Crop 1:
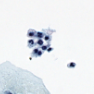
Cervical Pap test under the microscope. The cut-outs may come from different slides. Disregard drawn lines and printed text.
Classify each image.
Read as polymorphonuclear neutrophil(s).
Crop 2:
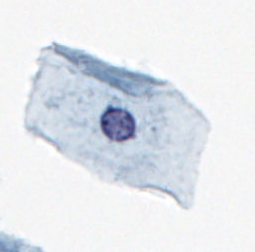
Intermediate squamous cell(s). Category: normal cellular component.
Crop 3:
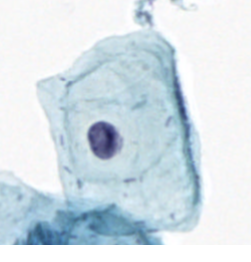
Read as intermediate squamous cell(s).
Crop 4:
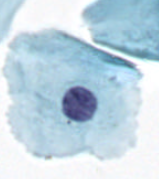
Seen here: intermediate squamous cell(s) (category: normal cellular component).
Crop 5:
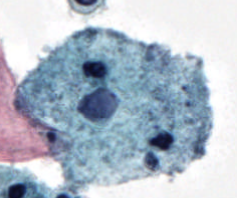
Seen here: intermediate squamous cell(s) (category: normal cellular component).
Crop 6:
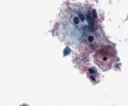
Interpretation: Trichomonas vaginalis.
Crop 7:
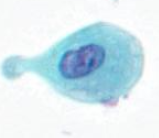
This shows ASC-H.
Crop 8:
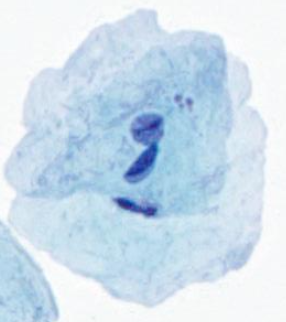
Interpretation: intermediate squamous cell(s).